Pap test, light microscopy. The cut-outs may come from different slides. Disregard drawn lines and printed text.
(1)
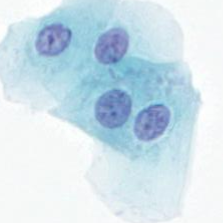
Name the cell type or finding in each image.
Interpretation: intermediate squamous cell(s).
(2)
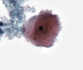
Read as superficial squamous cell(s).
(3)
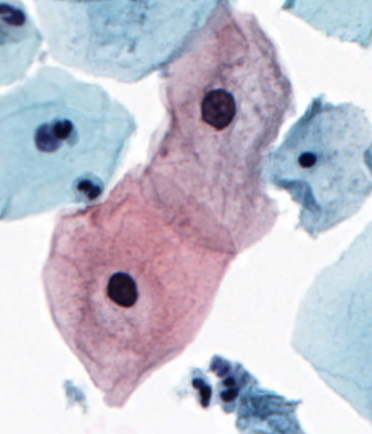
Interpretation: ASC-US.
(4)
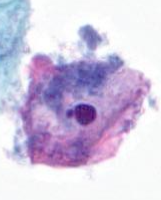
Seen here: Gardnerella vaginalis (shift in flora suggestive of bacterial vaginosis) (category: organism).
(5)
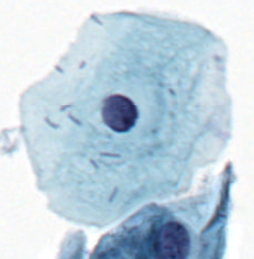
Intermediate squamous cell(s). Category: normal cellular component.